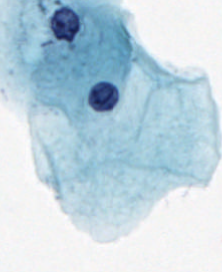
Cervical cytology, Papanicolaou stain.
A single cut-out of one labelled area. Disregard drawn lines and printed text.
Finding: intermediate squamous cell(s)
Category: normal cellular component